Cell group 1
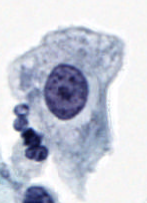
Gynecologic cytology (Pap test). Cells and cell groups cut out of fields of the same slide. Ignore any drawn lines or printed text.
Low-grade squamous intraepithelial lesion (LSIL). Category: epithelial cell abnormality, squamous.
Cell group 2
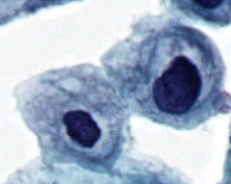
Seen here: high-grade squamous intraepithelial lesion (HSIL) (category: epithelial cell abnormality, squamous).
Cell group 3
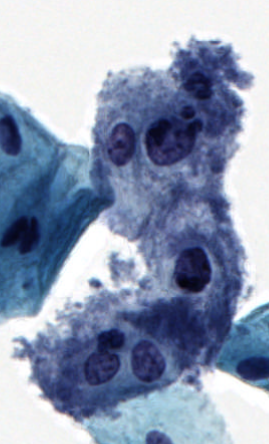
The finding here is low-grade squamous intraepithelial lesion (LSIL).
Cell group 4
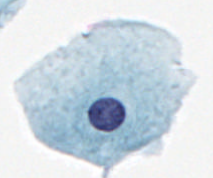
Seen here: intermediate squamous cell(s) (category: normal cellular component).
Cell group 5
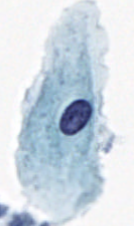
Seen here: intermediate squamous cell(s) (category: normal cellular component).
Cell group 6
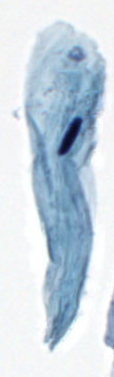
Intermediate squamous cell(s). Category: normal cellular component.